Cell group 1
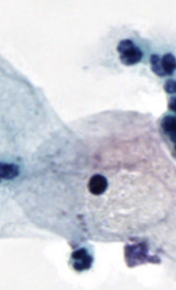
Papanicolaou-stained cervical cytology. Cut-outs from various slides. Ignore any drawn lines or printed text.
Superficial squamous cell(s).
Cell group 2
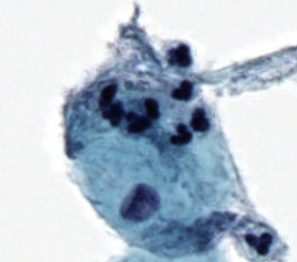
Interpretation: intermediate squamous cell(s).